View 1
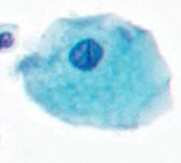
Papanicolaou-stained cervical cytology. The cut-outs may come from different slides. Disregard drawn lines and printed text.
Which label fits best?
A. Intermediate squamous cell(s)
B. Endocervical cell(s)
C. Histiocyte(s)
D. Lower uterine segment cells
A. Intermediate squamous cell(s)
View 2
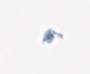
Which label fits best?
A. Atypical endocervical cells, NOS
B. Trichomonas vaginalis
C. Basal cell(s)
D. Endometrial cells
B. Trichomonas vaginalis
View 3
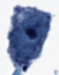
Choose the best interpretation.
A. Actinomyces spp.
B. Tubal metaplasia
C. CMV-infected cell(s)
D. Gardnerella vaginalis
D. Gardnerella vaginalis